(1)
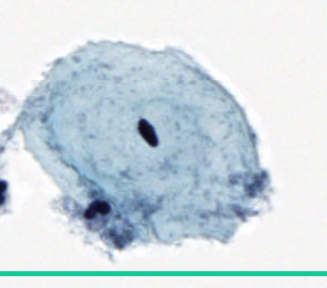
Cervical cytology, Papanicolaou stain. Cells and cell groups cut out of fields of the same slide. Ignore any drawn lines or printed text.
This shows superficial squamous cell(s).
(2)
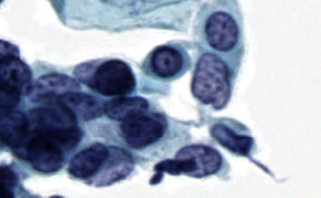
This shows high-grade squamous intraepithelial lesion (HSIL).
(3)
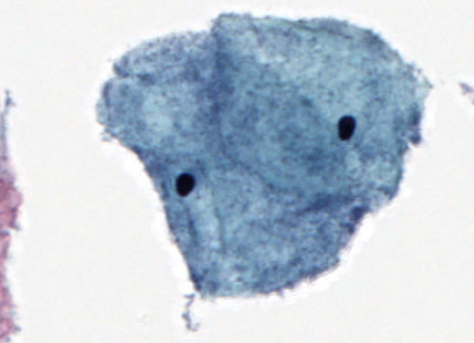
The finding here is superficial squamous cell(s).
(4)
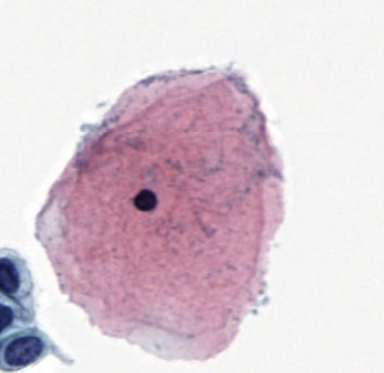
The finding here is superficial squamous cell(s).
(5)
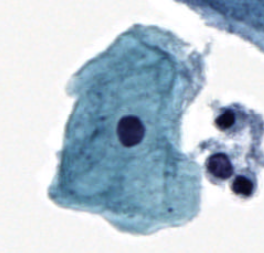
Intermediate squamous cell(s).
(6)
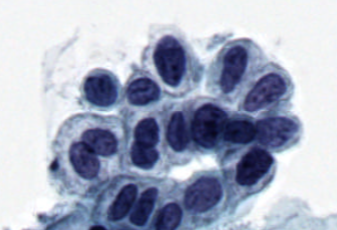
High-grade squamous intraepithelial lesion (HSIL).
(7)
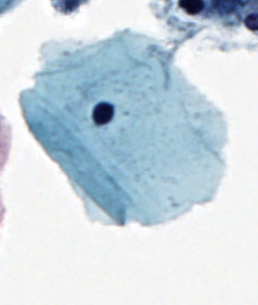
The finding here is superficial squamous cell(s).
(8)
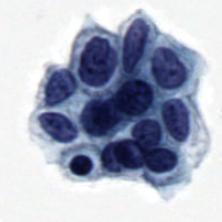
Read as high-grade squamous intraepithelial lesion (HSIL).